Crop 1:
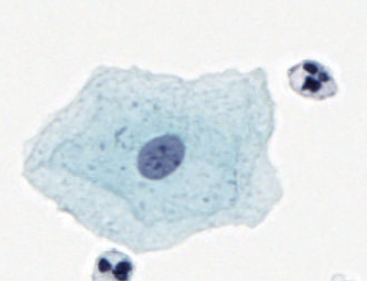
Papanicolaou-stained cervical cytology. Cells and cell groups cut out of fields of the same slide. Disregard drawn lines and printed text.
Seen here: intermediate squamous cell(s) (category: normal cellular component).
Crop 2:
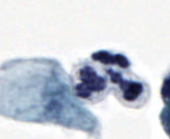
Read as polymorphonuclear neutrophil(s).
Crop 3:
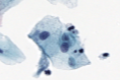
The finding here is intermediate squamous cell(s).
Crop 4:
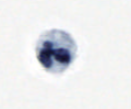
Read as polymorphonuclear neutrophil(s).
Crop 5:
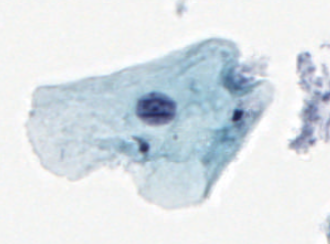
Read as intermediate squamous cell(s).
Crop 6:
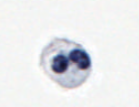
Polymorphonuclear neutrophil(s).
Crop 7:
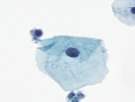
Seen here: intermediate squamous cell(s) (category: normal cellular component).
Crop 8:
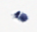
Polymorphonuclear neutrophil(s).